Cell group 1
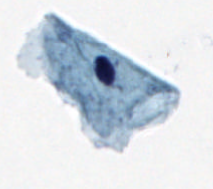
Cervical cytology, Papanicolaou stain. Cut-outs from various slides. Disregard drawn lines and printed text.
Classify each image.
Intermediate squamous cell(s). Category: normal cellular component.
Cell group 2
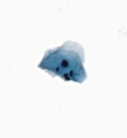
Read as intermediate squamous cell(s).